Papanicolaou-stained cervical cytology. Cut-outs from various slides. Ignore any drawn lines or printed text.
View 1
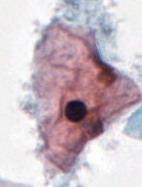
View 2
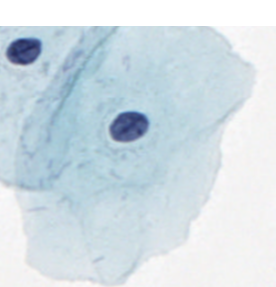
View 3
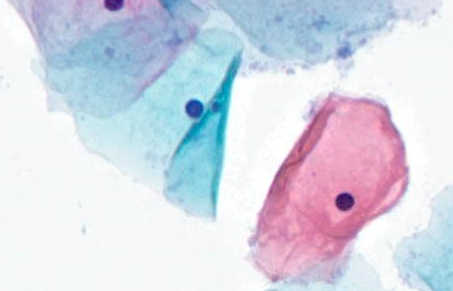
{"view_1": "superficial squamous cell(s)", "view_2": "intermediate squamous cell(s)", "view_3": "superficial squamous cell(s)"}